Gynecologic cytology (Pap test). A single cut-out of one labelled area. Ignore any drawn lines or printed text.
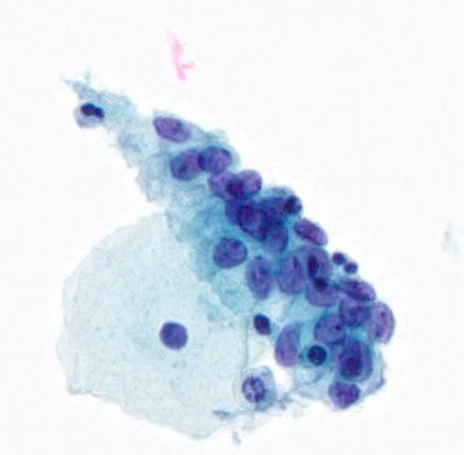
The finding here is endocervical cell(s).